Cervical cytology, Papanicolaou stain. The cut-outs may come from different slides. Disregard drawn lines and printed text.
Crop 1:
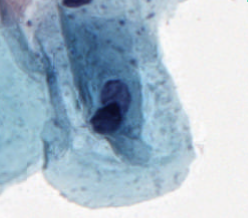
Intermediate squamous cell(s).
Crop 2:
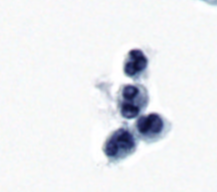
The finding here is polymorphonuclear neutrophil(s).